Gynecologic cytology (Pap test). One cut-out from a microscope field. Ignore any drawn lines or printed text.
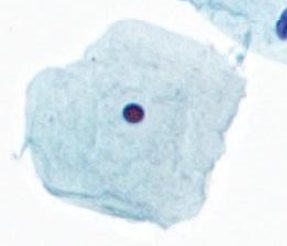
Seen here: superficial squamous cell(s) (category: normal cellular component).